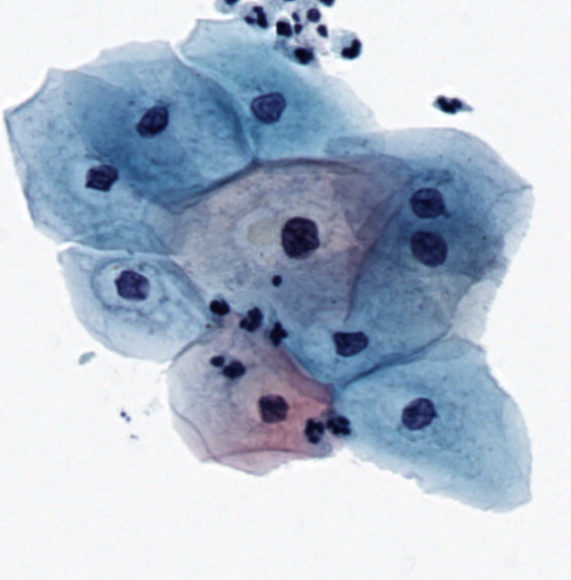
Gynecologic cytology (Pap test).
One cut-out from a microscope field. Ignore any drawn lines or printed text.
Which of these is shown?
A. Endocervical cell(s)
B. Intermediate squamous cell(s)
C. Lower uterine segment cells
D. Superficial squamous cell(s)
B. Intermediate squamous cell(s)